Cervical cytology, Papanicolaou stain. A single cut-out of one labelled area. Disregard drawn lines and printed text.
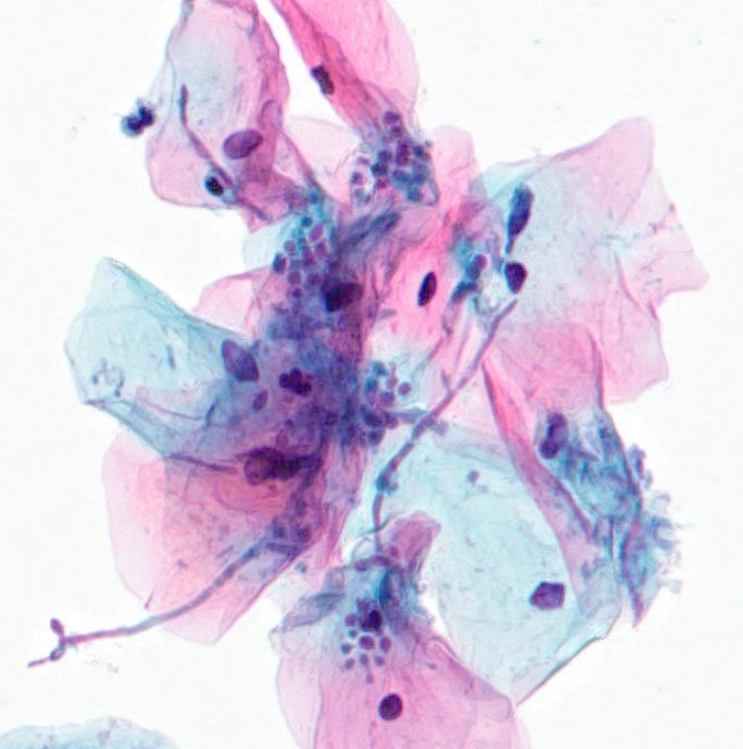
Interpretation: fungal organisms morphologically consistent with Candida spp.